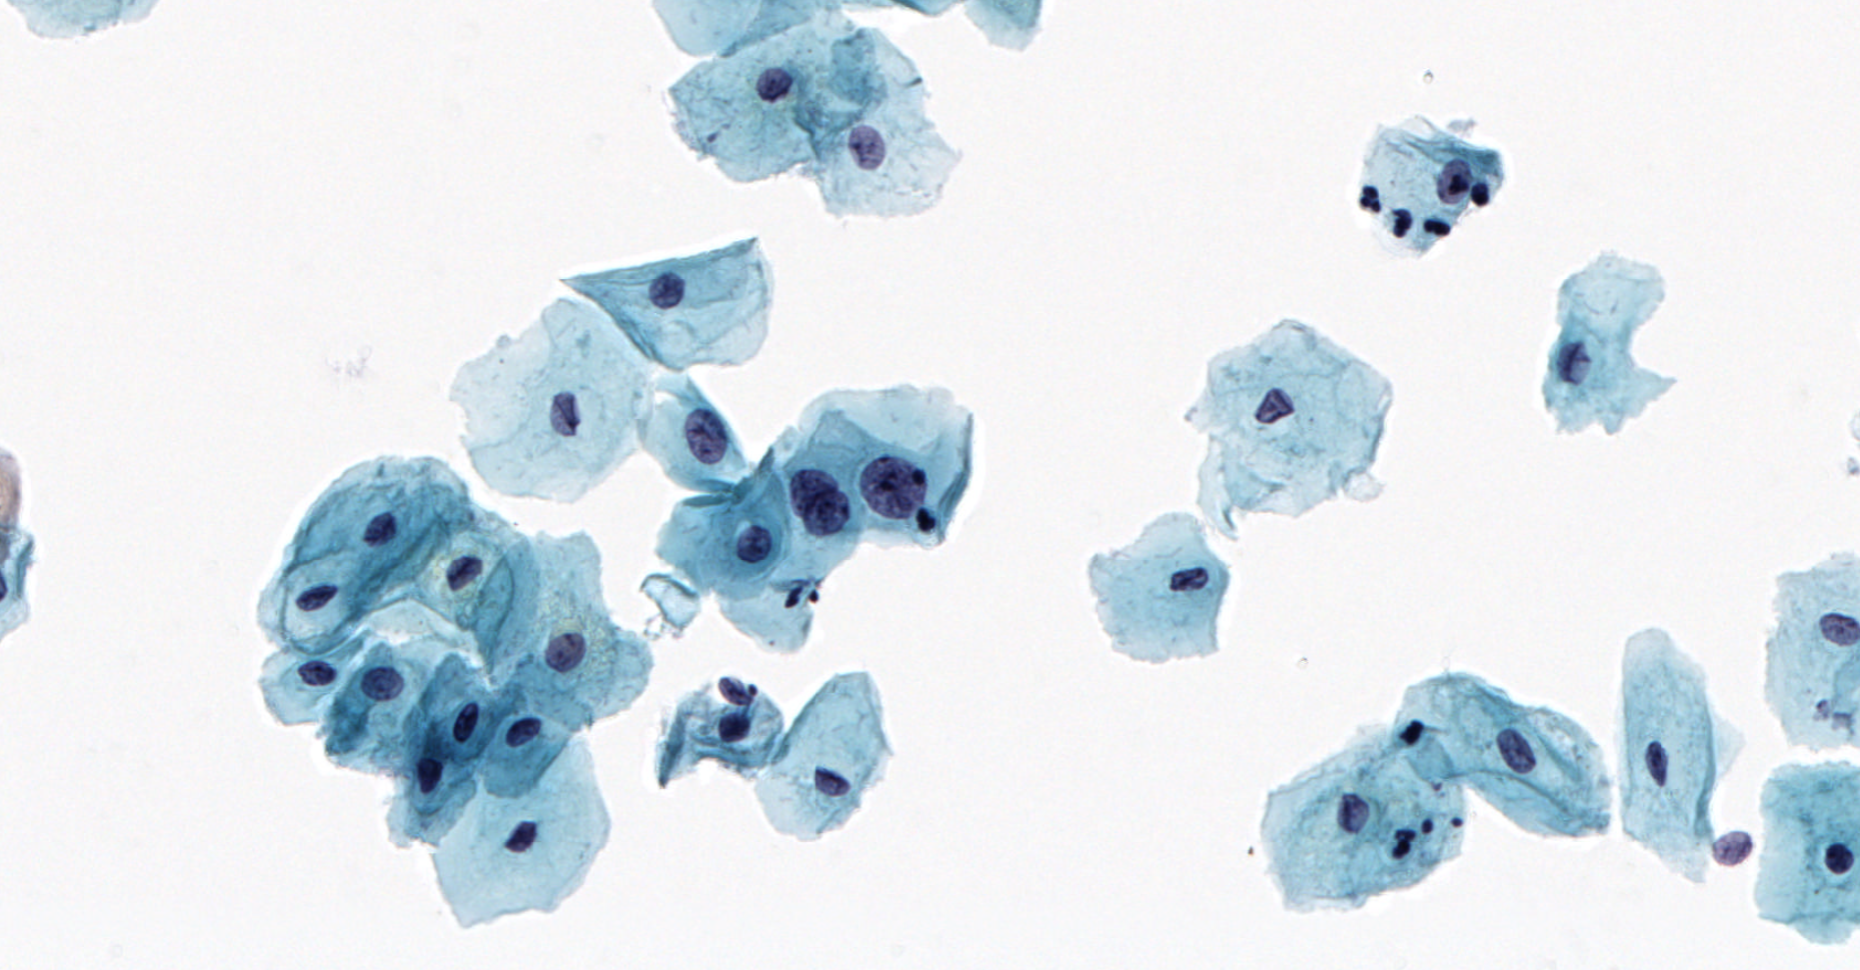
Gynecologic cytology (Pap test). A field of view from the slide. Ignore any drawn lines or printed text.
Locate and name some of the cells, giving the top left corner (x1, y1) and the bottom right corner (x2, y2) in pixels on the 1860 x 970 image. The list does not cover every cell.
Low-grade squamous intraepithelial lesion (LSIL) at x1=649, y1=330, x2=1034, y2=659